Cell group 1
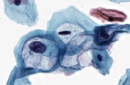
Cervical Pap test under the microscope.
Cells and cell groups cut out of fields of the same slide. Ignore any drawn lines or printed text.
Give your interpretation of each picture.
The finding here is low-grade squamous intraepithelial lesion (LSIL).
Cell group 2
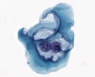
Seen here: low-grade squamous intraepithelial lesion (LSIL) (category: epithelial cell abnormality, squamous).